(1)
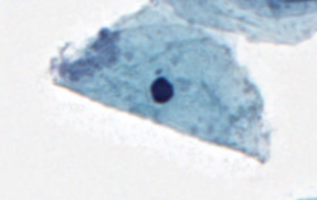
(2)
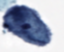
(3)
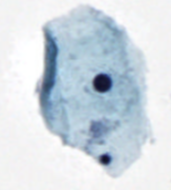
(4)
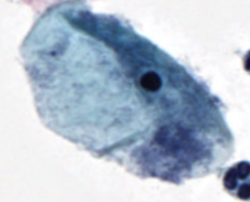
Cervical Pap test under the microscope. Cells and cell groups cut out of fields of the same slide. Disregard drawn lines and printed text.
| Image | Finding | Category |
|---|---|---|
| 1 | superficial squamous cell(s) | normal cellular component |
| 2 | shift in flora suggestive of bacterial vaginosis | organism |
| 3 | superficial squamous cell(s) | normal cellular component |
| 4 | superficial squamous cell(s) | normal cellular component |